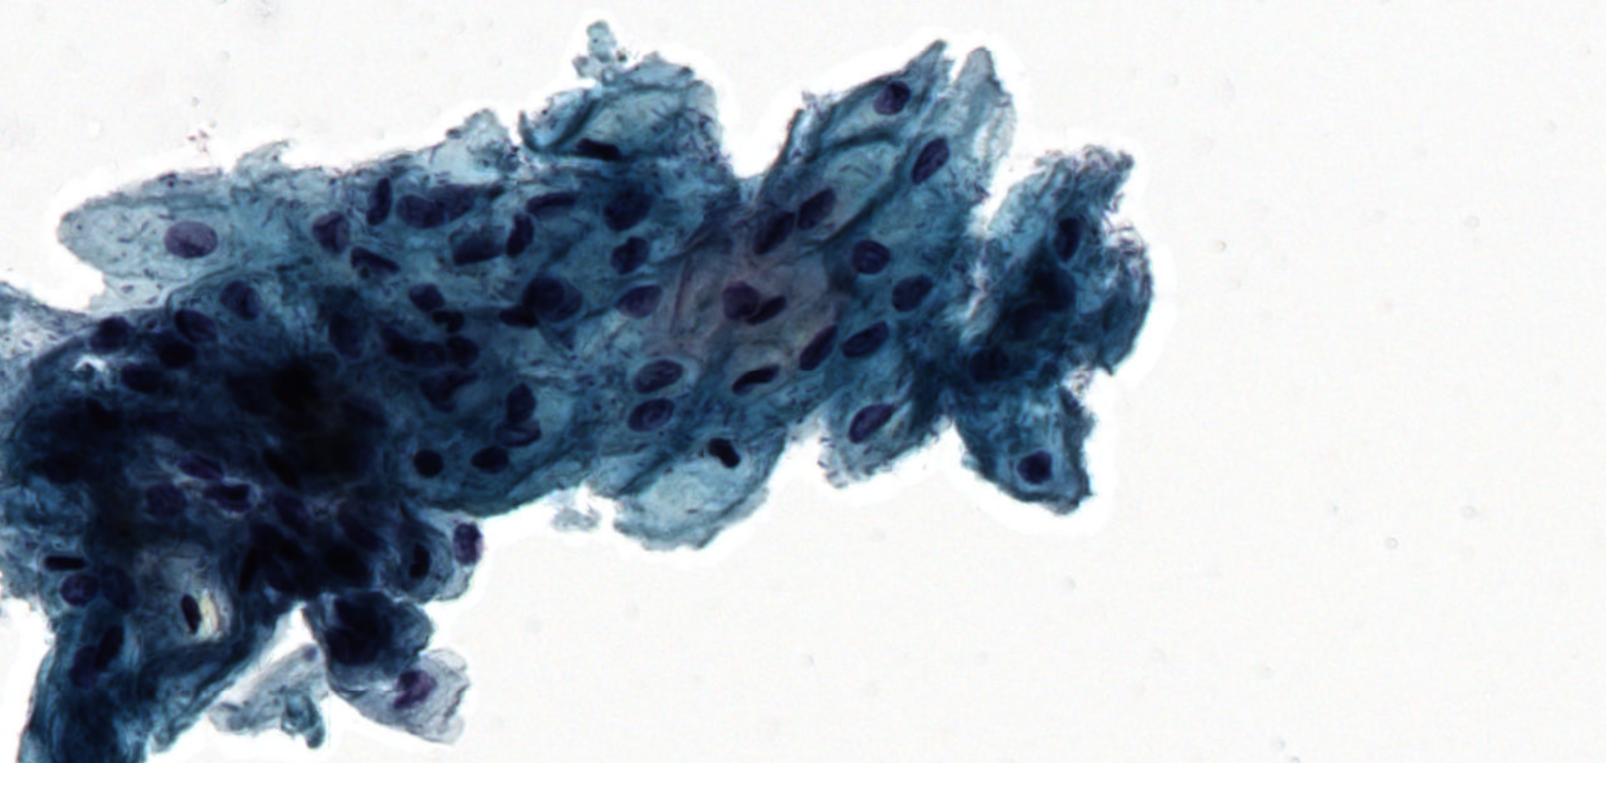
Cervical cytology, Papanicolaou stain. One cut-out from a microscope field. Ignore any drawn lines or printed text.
Finding: intermediate squamous cell(s)
Category: normal cellular component